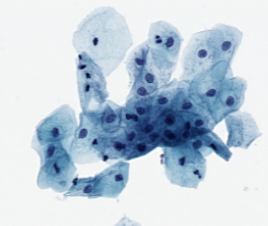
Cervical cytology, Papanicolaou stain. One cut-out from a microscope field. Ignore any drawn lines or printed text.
Intermediate squamous cell(s).